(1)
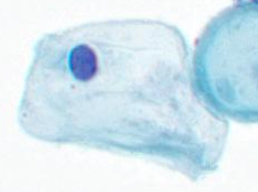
Cervical cytology, Papanicolaou stain.
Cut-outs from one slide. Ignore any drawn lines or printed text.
Seen here: intermediate squamous cell(s) (category: normal cellular component).
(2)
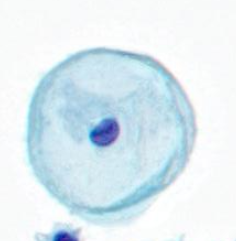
Seen here: intermediate squamous cell(s) (category: normal cellular component).
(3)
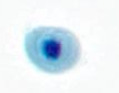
This shows squamous metaplasia.